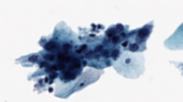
Cervical Pap test under the microscope.
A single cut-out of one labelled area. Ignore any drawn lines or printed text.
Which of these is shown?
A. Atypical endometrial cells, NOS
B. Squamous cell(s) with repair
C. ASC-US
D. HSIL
B. Squamous cell(s) with repair